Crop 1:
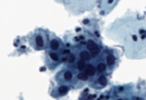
Gynecologic cytology (Pap test).
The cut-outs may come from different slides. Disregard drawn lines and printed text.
HSIL. Category: epithelial cell abnormality, squamous.
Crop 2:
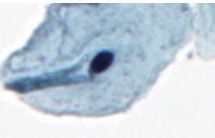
This shows superficial squamous cell(s).
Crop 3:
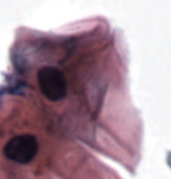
Keratotic change. Category: non-neoplastic finding.
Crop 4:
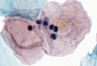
Superficial squamous cell(s).